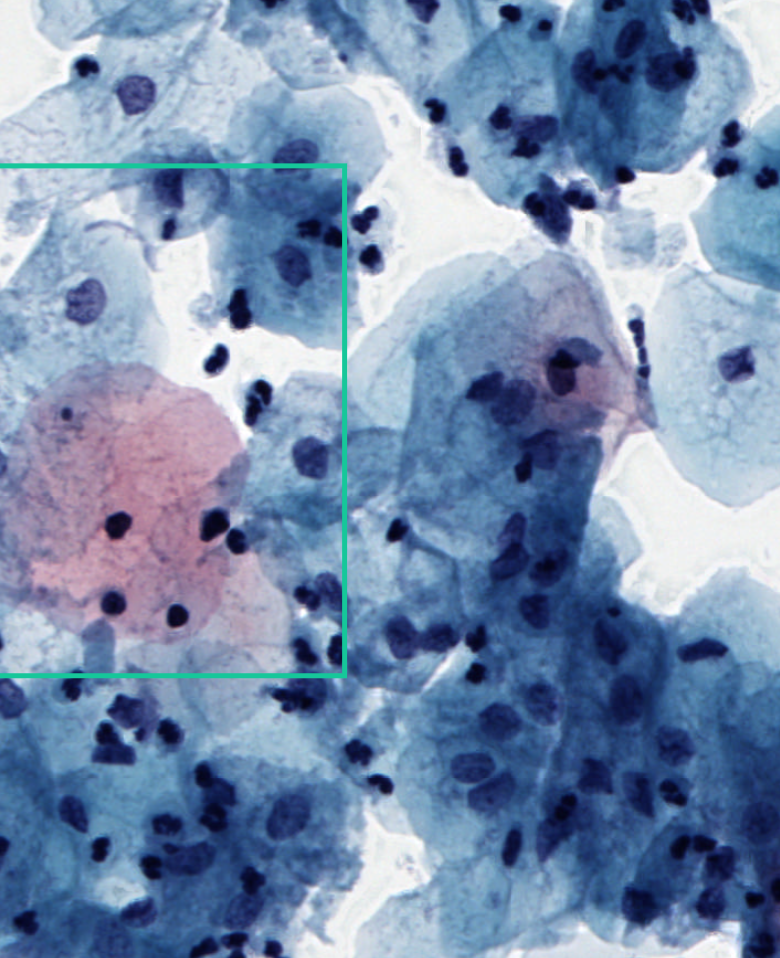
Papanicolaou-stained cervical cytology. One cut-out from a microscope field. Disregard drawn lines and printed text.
Interpretation: Gardnerella vaginalis.